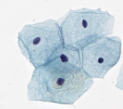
Cervical cytology, Papanicolaou stain.
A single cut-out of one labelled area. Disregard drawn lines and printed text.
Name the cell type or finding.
Seen here: superficial squamous cell(s) (category: normal cellular component).